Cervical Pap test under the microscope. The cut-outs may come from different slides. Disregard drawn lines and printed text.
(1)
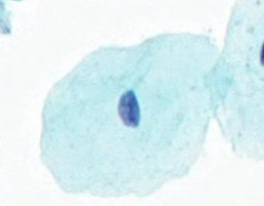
Read as intermediate squamous cell(s).
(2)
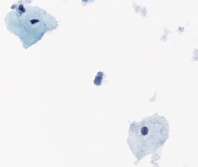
Read as Trichomonas vaginalis.
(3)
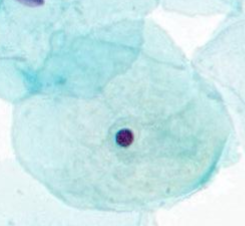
The finding here is superficial squamous cell(s).